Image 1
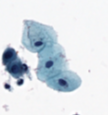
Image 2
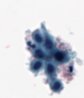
Cervical cytology, Papanicolaou stain.
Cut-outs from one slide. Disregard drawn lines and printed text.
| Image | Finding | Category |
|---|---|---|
| 1 | intermediate squamous cell(s) | normal cellular component |
| 2 | parabasal cell(s) | normal cellular component |